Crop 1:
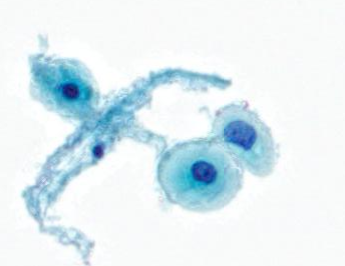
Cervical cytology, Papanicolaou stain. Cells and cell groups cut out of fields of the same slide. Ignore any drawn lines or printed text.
This shows parabasal cell(s).
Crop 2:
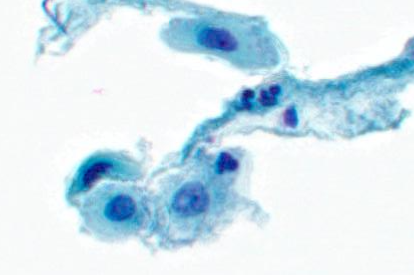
Read as parabasal cell(s).
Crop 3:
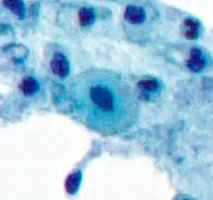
Interpretation: squamous metaplasia.
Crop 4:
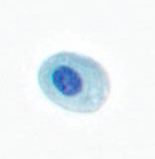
Parabasal cell(s).
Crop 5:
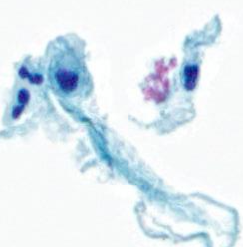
The finding here is squamous metaplasia.
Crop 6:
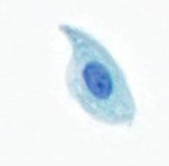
Interpretation: squamous metaplasia.